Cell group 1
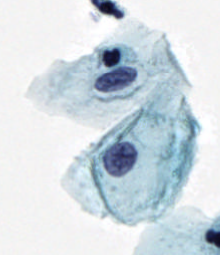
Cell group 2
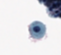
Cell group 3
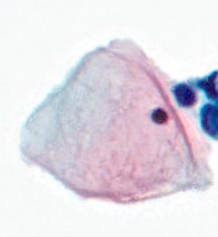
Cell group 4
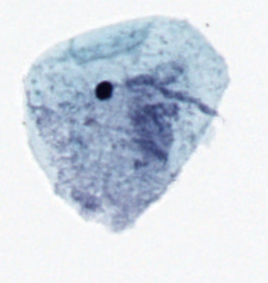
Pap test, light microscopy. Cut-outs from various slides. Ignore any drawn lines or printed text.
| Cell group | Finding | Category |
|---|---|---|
| 1 | intermediate squamous cell(s) | normal cellular component |
| 2 | parabasal cell(s) | normal cellular component |
| 3 | superficial squamous cell(s) | normal cellular component |
| 4 | superficial squamous cell(s) | normal cellular component |